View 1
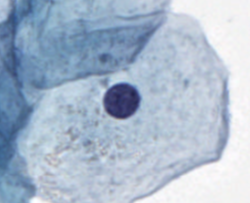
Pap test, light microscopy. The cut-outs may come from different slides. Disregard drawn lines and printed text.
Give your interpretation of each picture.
The finding here is intermediate squamous cell(s).
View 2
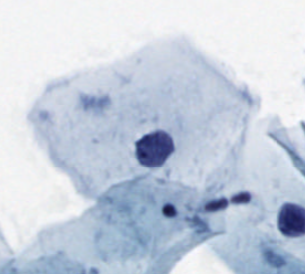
This shows intermediate squamous cell(s).